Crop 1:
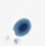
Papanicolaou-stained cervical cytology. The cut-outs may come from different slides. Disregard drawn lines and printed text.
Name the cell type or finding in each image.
The finding here is basal cell(s).
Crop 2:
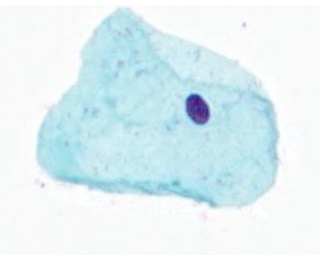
The finding here is superficial squamous cell(s).